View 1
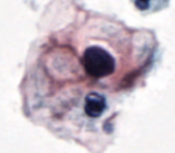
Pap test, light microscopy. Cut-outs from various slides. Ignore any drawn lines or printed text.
{"finding": "ASC-US", "category": "epithelial cell abnormality, squamous"}
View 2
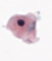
{"finding": "keratotic change", "category": "non-neoplastic finding"}
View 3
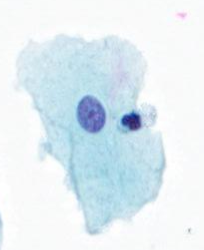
{"finding": "intermediate squamous cell(s)", "category": "normal cellular component"}
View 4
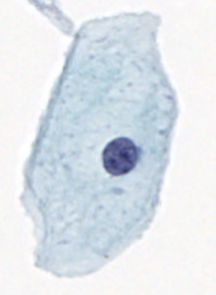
{"finding": "intermediate squamous cell(s)", "category": "normal cellular component"}
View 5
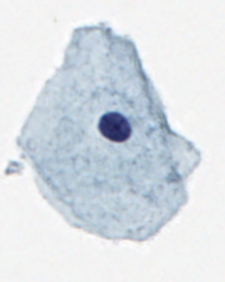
{"finding": "superficial squamous cell(s)", "category": "normal cellular component"}
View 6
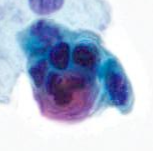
{"finding": "LSIL", "category": "epithelial cell abnormality, squamous"}
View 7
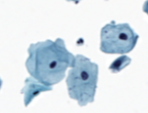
{"finding": "intermediate squamous cell(s)", "category": "normal cellular component"}
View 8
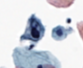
{"finding": "LSIL", "category": "epithelial cell abnormality, squamous"}